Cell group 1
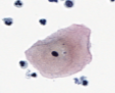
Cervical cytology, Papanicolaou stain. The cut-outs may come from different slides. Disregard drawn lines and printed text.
{"finding": "superficial squamous cell(s)", "category": "normal cellular component"}
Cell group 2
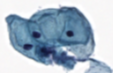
{"finding": "superficial squamous cell(s)", "category": "normal cellular component"}
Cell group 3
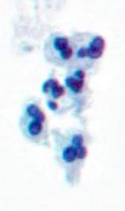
{"finding": "neutrophil(s)"}
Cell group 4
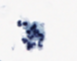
{"finding": "neutrophil(s)"}
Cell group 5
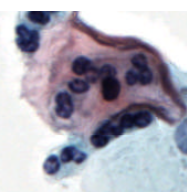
{"finding": "superficial squamous cell(s)", "category": "normal cellular component"}